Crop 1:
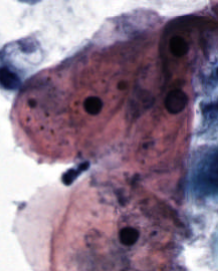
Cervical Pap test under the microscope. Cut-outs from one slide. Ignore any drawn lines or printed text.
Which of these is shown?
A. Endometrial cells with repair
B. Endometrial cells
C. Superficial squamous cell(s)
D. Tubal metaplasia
C. Superficial squamous cell(s)
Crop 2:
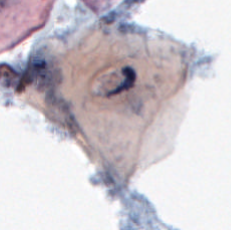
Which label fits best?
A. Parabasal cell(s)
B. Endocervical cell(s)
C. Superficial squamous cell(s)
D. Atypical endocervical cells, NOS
C. Superficial squamous cell(s)